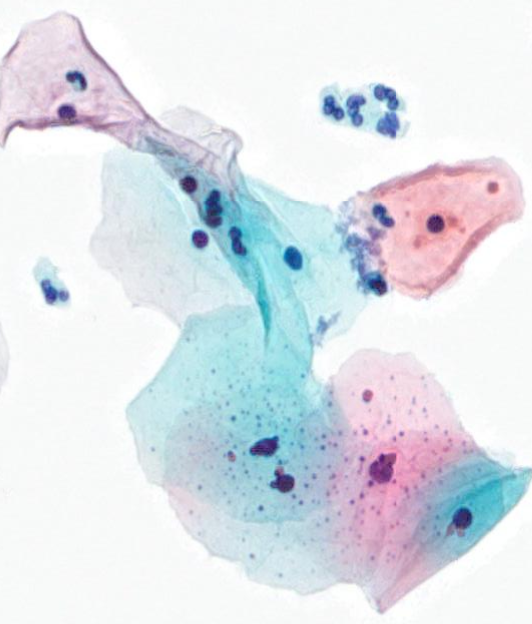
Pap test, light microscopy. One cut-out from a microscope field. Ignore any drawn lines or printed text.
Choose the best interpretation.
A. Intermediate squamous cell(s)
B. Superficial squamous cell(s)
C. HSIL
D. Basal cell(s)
B. Superficial squamous cell(s)